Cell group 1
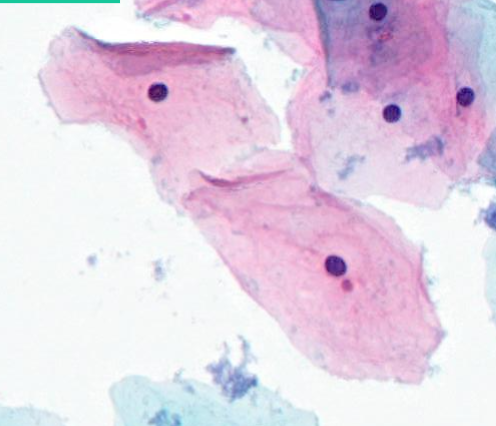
Papanicolaou-stained cervical cytology.
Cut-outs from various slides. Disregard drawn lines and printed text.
Read as superficial squamous cell(s).
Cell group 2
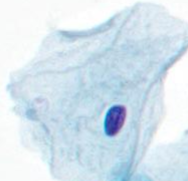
The finding here is intermediate squamous cell(s).
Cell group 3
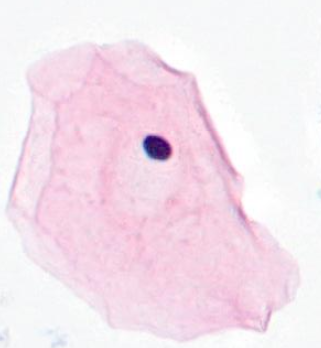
Seen here: superficial squamous cell(s) (category: normal cellular component).